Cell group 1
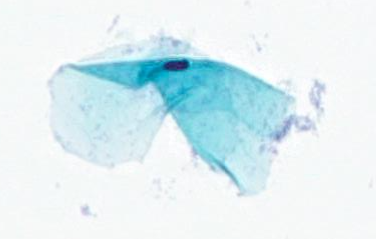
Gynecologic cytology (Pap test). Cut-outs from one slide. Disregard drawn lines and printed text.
Finding: superficial squamous cell(s)
Category: normal cellular component
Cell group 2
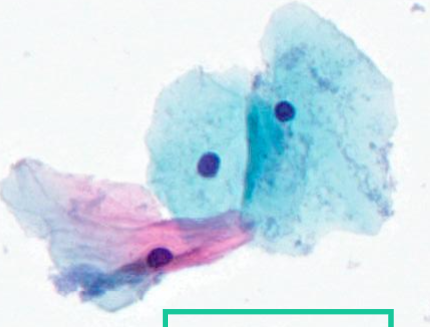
Finding: superficial squamous cell(s)
Category: normal cellular component
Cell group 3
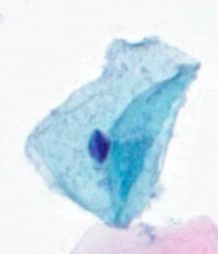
Finding: superficial squamous cell(s)
Category: normal cellular component
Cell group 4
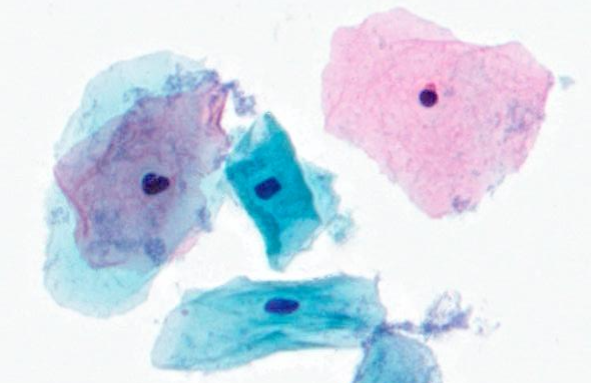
Finding: superficial squamous cell(s)
Category: normal cellular component
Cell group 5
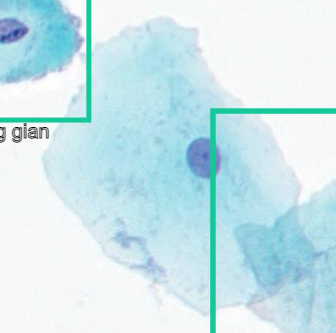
Finding: intermediate squamous cell(s)
Category: normal cellular component
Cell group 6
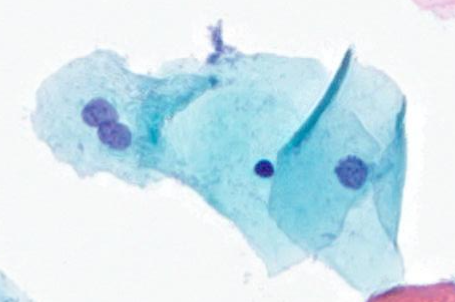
Finding: intermediate squamous cell(s)
Category: normal cellular component
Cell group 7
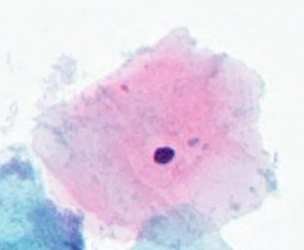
Finding: superficial squamous cell(s)
Category: normal cellular component
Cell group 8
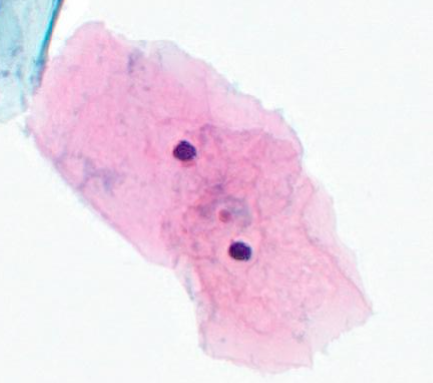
Finding: superficial squamous cell(s)
Category: normal cellular component